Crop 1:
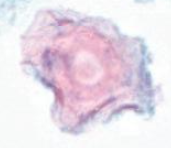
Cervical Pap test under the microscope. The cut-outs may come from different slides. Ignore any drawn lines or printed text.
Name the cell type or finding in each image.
This shows superficial squamous cell(s).
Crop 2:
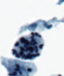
The finding here is polymorphonuclear neutrophil(s).
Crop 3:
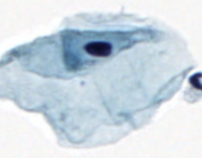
Read as superficial squamous cell(s).
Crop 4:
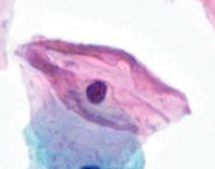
Superficial squamous cell(s). Category: normal cellular component.
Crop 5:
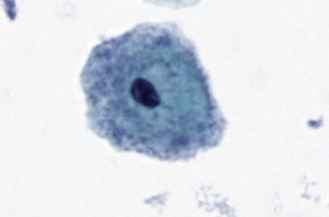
Seen here: superficial squamous cell(s) (category: normal cellular component).
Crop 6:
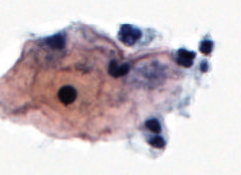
Interpretation: superficial squamous cell(s).